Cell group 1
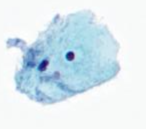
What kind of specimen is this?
Papanicolaou-stained cervical cytology.
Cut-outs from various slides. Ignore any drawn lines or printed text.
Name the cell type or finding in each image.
Superficial squamous cell(s). Category: normal cellular component.
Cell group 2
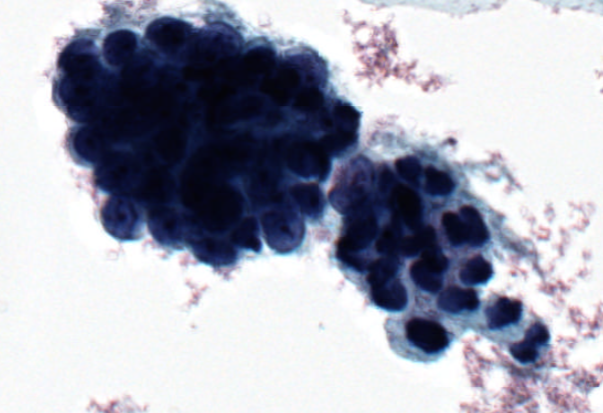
Endocervical adenocarcinoma.